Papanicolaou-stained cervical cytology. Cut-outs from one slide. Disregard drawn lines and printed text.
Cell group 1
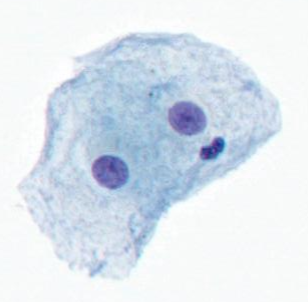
The finding here is intermediate squamous cell(s).
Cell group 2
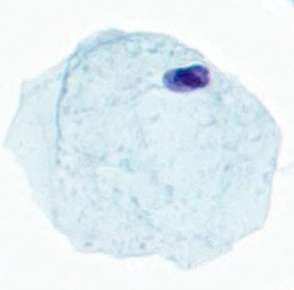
Intermediate squamous cell(s).
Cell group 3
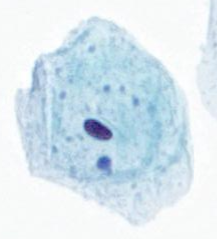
Read as superficial squamous cell(s).
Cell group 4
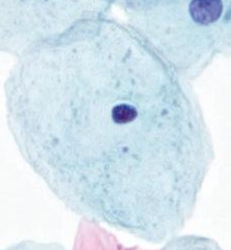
The finding here is superficial squamous cell(s).